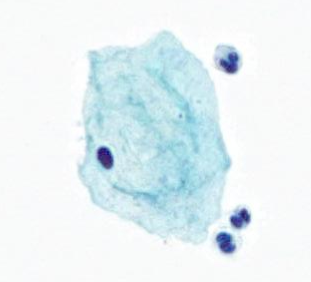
Pap test, light microscopy.
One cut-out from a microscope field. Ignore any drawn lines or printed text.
This shows superficial squamous cell(s).